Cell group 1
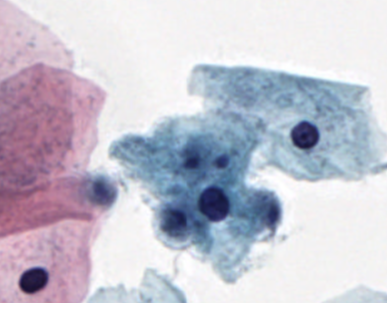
Gynecologic cytology (Pap test).
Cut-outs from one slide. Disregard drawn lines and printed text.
Read as Trichomonas vaginalis.
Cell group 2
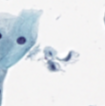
The finding here is Trichomonas vaginalis.
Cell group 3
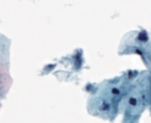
Seen here: Trichomonas vaginalis (category: organism).
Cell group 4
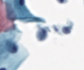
The finding here is Trichomonas vaginalis.
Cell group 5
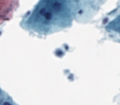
This shows Trichomonas vaginalis.